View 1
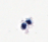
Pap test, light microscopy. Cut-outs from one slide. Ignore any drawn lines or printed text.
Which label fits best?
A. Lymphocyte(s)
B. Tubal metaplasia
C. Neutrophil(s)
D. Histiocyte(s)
C. Neutrophil(s)
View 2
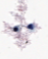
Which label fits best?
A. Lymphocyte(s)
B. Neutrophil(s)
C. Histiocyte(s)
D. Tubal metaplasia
B. Neutrophil(s)
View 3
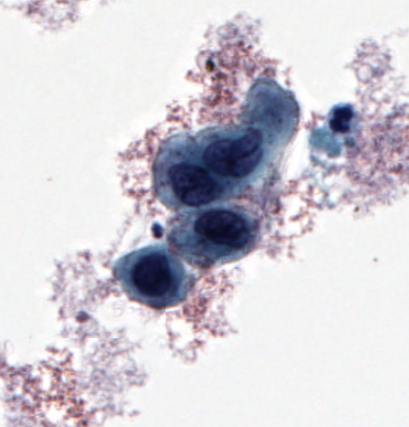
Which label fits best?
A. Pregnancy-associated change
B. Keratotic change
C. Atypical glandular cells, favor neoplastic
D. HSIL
D. HSIL